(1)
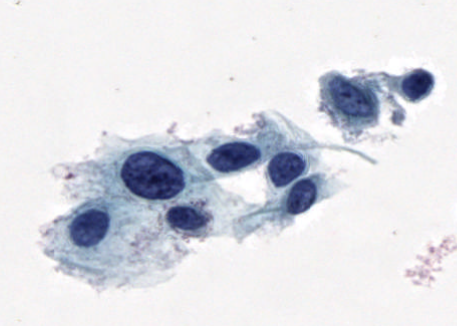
Cervical Pap test under the microscope.
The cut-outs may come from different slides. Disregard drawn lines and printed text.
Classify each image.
High-grade squamous intraepithelial lesion (HSIL). Category: epithelial cell abnormality, squamous.
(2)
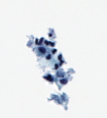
The finding here is polymorphonuclear neutrophil(s).
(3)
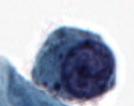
Seen here: ASC-H (category: epithelial cell abnormality, squamous).
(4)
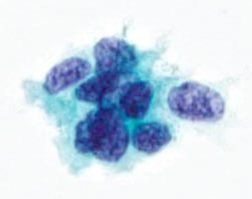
High-grade squamous intraepithelial lesion (HSIL).
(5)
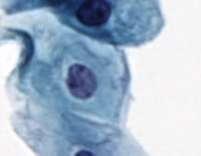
Intermediate squamous cell(s).